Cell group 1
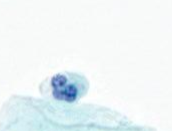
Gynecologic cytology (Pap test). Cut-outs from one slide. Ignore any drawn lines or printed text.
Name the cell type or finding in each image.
The finding here is polymorphonuclear neutrophil(s).
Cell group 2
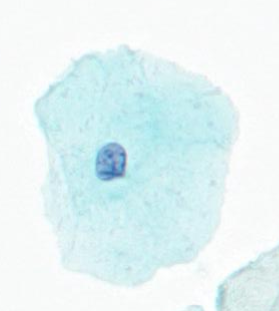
Interpretation: intermediate squamous cell(s).
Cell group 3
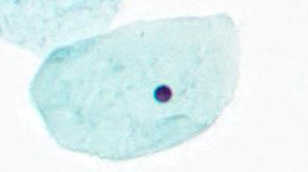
Read as superficial squamous cell(s).
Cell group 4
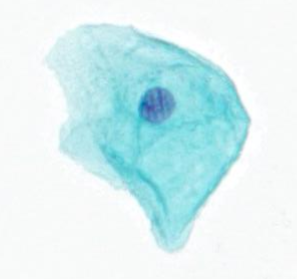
Interpretation: intermediate squamous cell(s).
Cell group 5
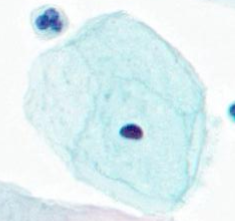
Seen here: superficial squamous cell(s) (category: normal cellular component).
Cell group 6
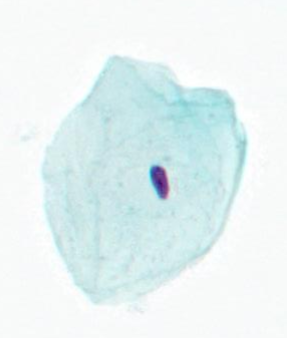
Superficial squamous cell(s).
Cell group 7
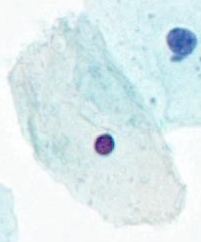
The finding here is superficial squamous cell(s).
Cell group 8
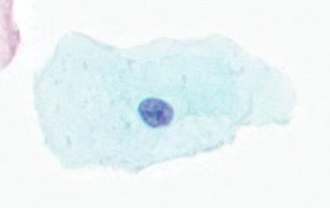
The finding here is intermediate squamous cell(s).